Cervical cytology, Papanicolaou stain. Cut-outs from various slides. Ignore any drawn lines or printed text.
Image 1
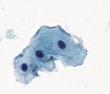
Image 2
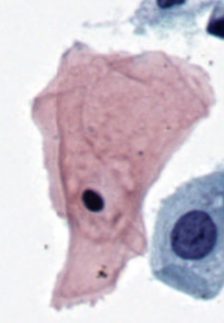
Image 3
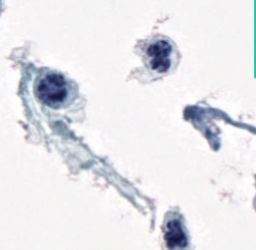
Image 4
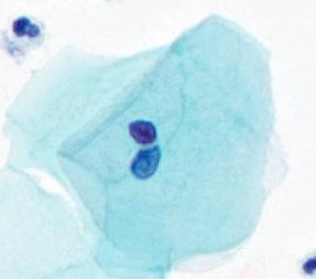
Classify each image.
Image 1: intermediate squamous cell(s)
Image 2: superficial squamous cell(s)
Image 3: neutrophil(s)
Image 4: superficial squamous cell(s)